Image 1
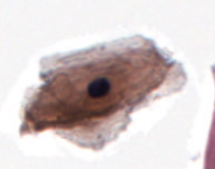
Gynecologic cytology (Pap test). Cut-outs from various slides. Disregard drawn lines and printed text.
This shows superficial squamous cell(s).
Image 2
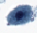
Seen here: atypical squamous cells of undetermined significance (ASC-US) (category: epithelial cell abnormality, squamous).
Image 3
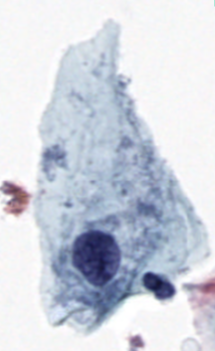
Seen here: atypical squamous cells of undetermined significance (ASC-US) (category: epithelial cell abnormality, squamous).
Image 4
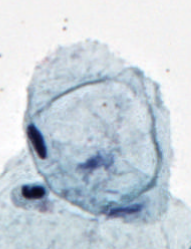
The finding here is intermediate squamous cell(s).
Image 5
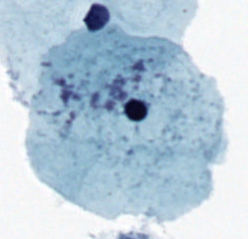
This shows superficial squamous cell(s).